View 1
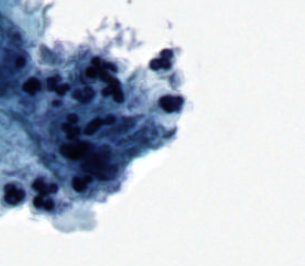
Gynecologic cytology (Pap test).
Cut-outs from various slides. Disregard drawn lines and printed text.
Polymorphonuclear neutrophil(s).
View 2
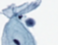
Trichomonas vaginalis. Category: organism.
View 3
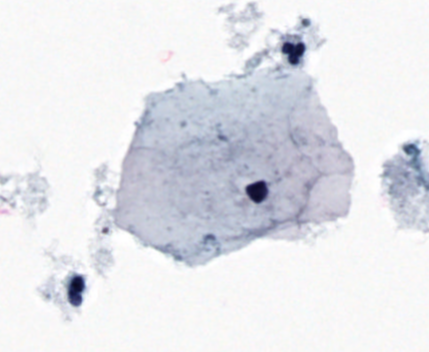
Superficial squamous cell(s). Category: normal cellular component.
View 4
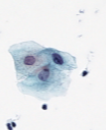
Read as intermediate squamous cell(s).
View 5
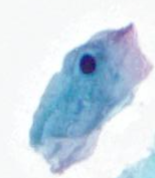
Interpretation: superficial squamous cell(s).
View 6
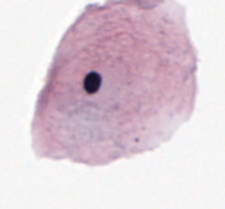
Superficial squamous cell(s).
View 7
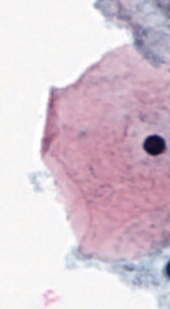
Superficial squamous cell(s).
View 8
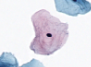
Read as superficial squamous cell(s).